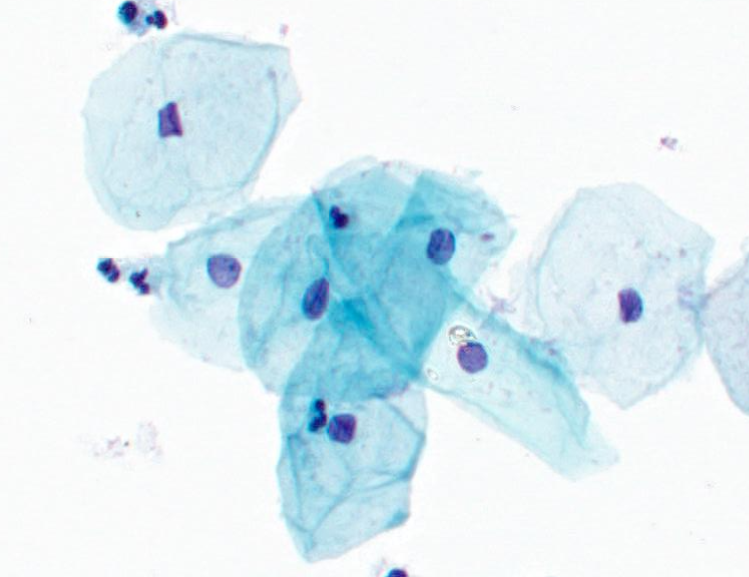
Cervical Pap test under the microscope.
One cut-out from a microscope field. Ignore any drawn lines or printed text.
Finding: intermediate squamous cell(s)
Category: normal cellular component